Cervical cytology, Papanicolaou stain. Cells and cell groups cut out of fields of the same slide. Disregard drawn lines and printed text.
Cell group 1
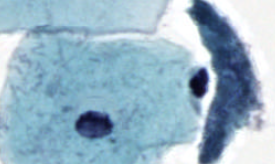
Finding: intermediate squamous cell(s)
Category: normal cellular component
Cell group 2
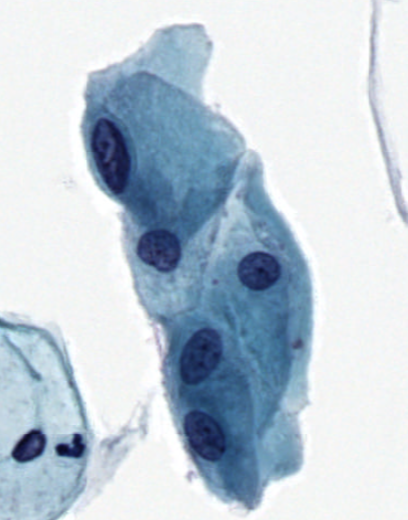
Finding: squamous metaplasia
Category: non-neoplastic finding
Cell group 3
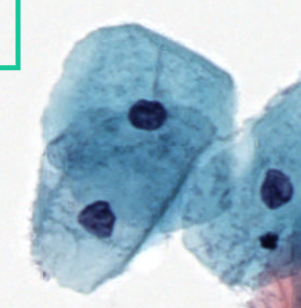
Finding: intermediate squamous cell(s)
Category: normal cellular component
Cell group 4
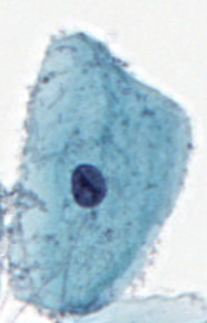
Finding: intermediate squamous cell(s)
Category: normal cellular component
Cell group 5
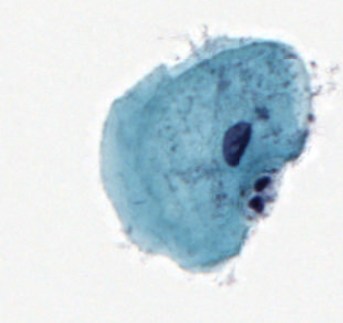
Finding: intermediate squamous cell(s)
Category: normal cellular component